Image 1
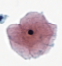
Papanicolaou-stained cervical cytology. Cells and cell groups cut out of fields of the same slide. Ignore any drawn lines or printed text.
Interpretation: superficial squamous cell(s).
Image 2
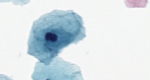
Intermediate squamous cell(s).
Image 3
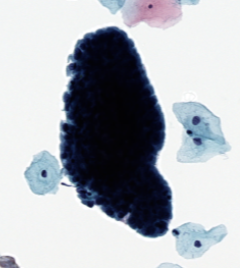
This shows endometrial cells.
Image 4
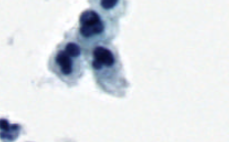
Read as polymorphonuclear neutrophil(s).
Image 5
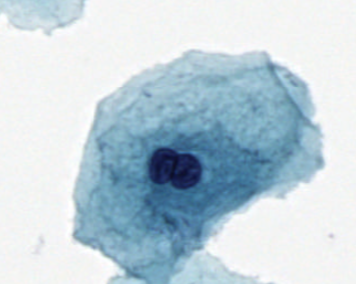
Intermediate squamous cell(s).
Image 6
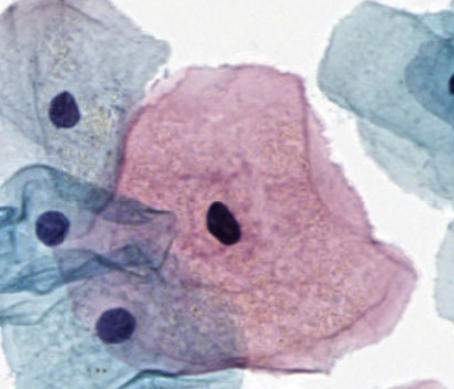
Intermediate squamous cell(s). Category: normal cellular component.
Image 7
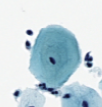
Superficial squamous cell(s).
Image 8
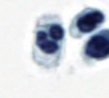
Interpretation: polymorphonuclear neutrophil(s).